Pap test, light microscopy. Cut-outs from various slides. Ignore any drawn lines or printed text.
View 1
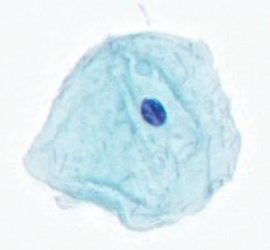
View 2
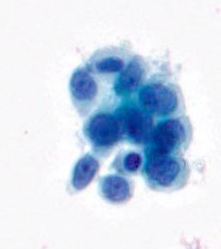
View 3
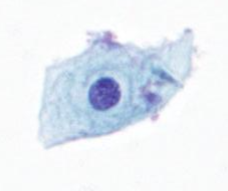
View 1: intermediate squamous cell(s)
View 2: high-grade squamous intraepithelial lesion (HSIL)
View 3: intermediate squamous cell(s)